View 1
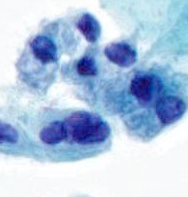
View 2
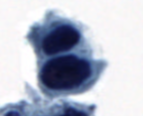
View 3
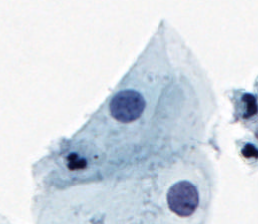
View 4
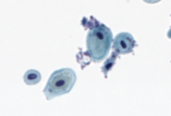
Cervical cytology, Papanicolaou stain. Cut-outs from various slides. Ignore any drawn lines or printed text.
View 1: atypical endocervical cells, favor neoplastic
View 2: high-grade squamous intraepithelial lesion (HSIL)
View 3: intermediate squamous cell(s)
View 4: parabasal cell(s)